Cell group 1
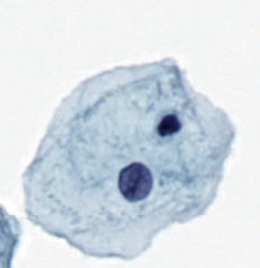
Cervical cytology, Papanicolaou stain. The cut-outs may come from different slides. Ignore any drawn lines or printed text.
This shows intermediate squamous cell(s).
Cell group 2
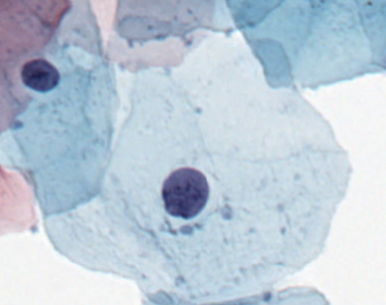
Interpretation: intermediate squamous cell(s).
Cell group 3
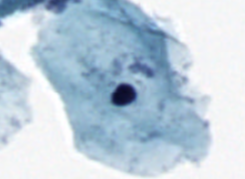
Superficial squamous cell(s). Category: normal cellular component.
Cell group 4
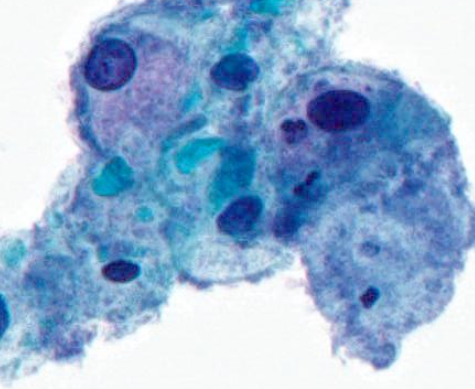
This shows LSIL.